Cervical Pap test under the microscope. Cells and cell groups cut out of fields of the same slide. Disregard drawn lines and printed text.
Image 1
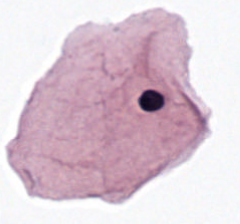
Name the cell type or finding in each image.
The finding here is superficial squamous cell(s).
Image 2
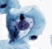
Low-grade squamous intraepithelial lesion (LSIL). Category: epithelial cell abnormality, squamous.
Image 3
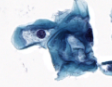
The finding here is low-grade squamous intraepithelial lesion (LSIL).
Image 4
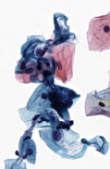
Interpretation: low-grade squamous intraepithelial lesion (LSIL).